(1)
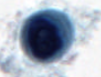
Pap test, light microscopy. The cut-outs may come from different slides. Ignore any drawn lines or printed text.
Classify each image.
Seen here: parabasal cell(s) (category: normal cellular component).
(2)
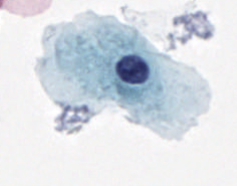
Seen here: intermediate squamous cell(s) (category: normal cellular component).
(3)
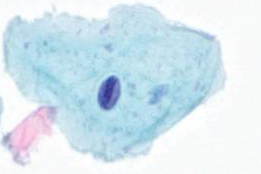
Read as intermediate squamous cell(s).
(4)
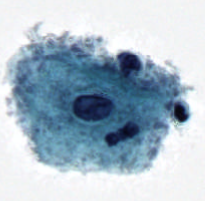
Read as intermediate squamous cell(s).